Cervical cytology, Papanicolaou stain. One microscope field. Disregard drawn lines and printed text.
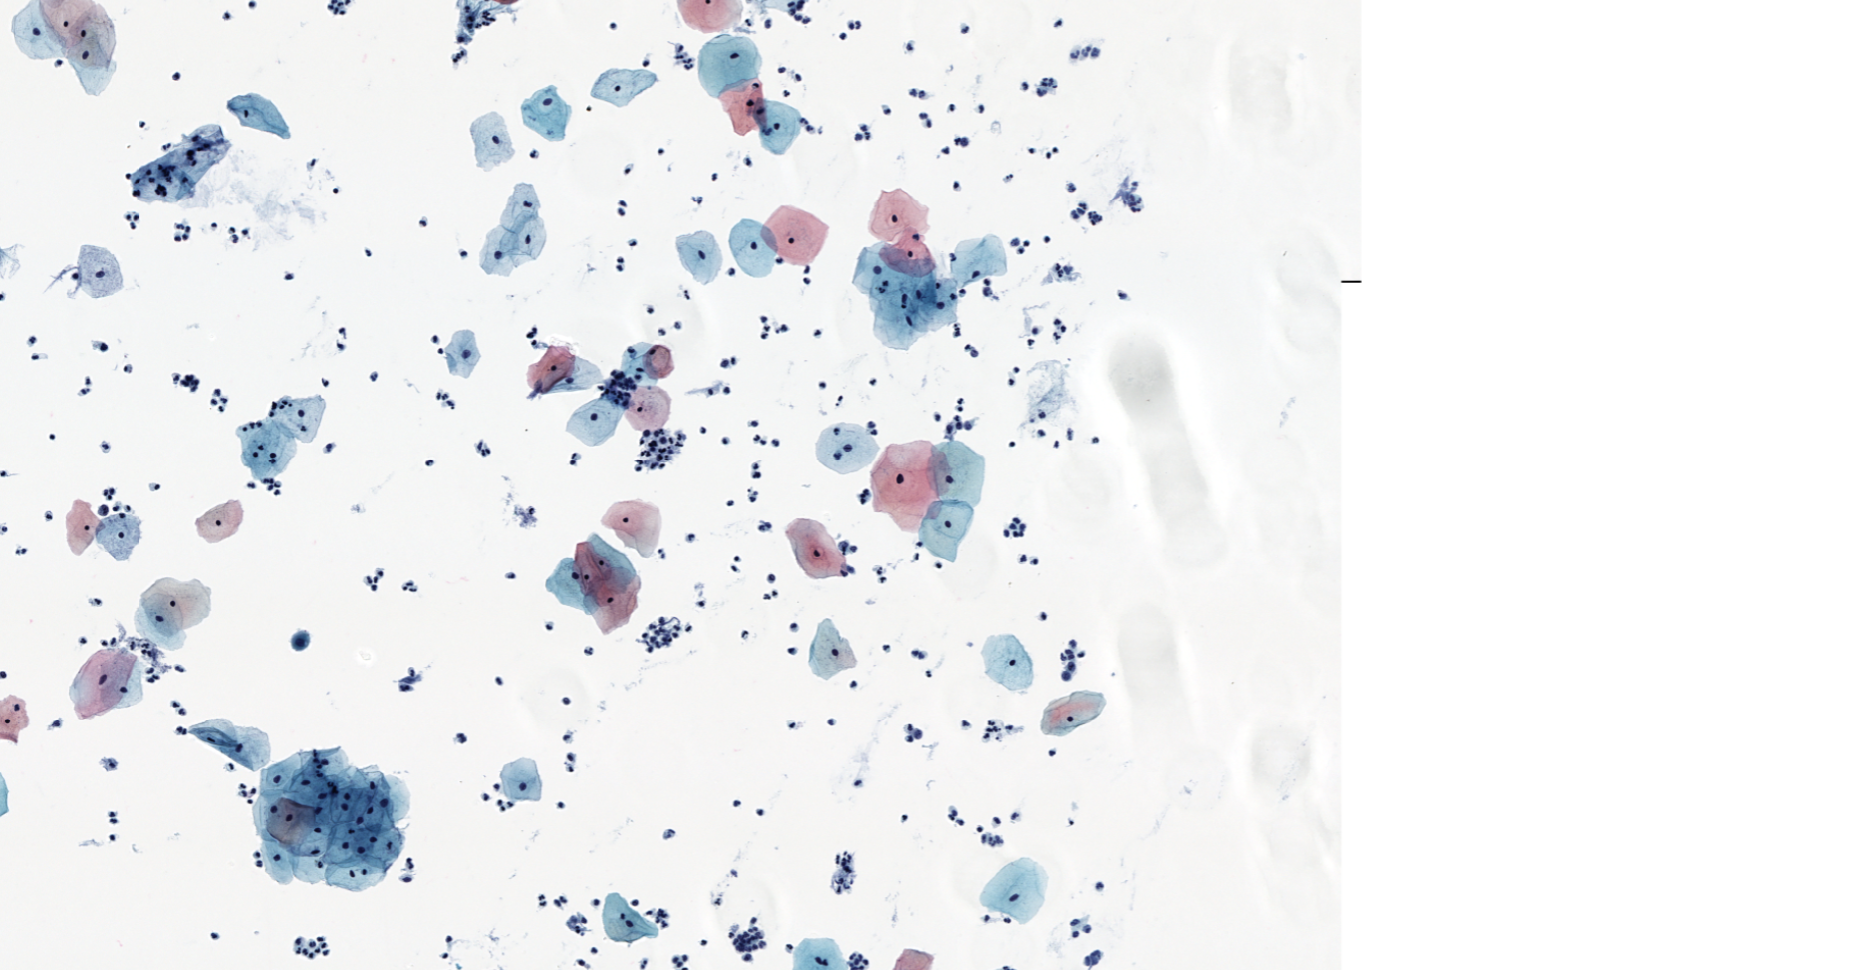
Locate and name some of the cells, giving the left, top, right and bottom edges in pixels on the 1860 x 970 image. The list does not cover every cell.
Intermediate squamous cell(s) at left=865, top=425, right=1029, bottom=556